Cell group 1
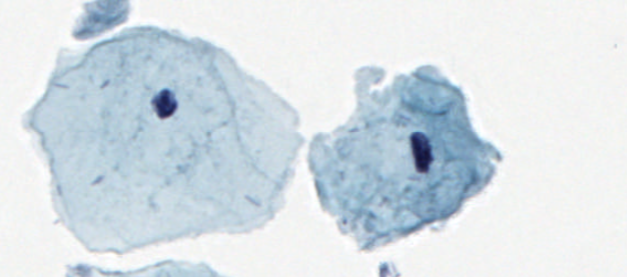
Gynecologic cytology (Pap test).
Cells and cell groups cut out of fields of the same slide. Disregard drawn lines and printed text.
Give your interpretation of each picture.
Superficial squamous cell(s). Category: normal cellular component.
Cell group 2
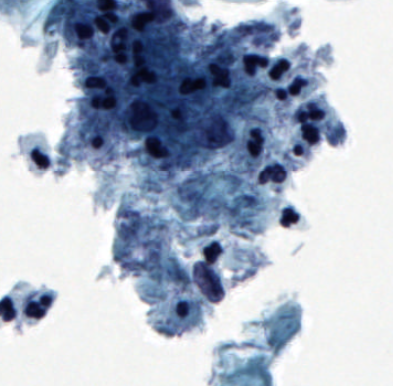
Polymorphonuclear neutrophil(s).
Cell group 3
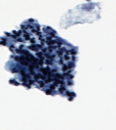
Read as polymorphonuclear neutrophil(s).
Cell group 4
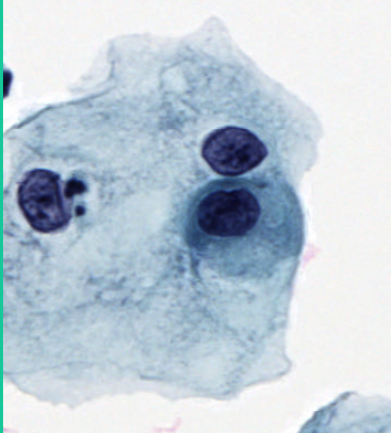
Interpretation: atypical squamous cells of undetermined significance (ASC-US).
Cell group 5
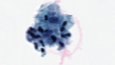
The finding here is polymorphonuclear neutrophil(s).